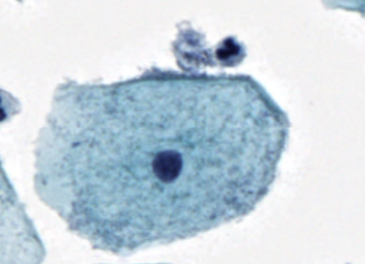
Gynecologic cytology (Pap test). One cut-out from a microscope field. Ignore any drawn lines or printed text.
{"finding": "intermediate squamous cell(s)", "category": "normal cellular component"}